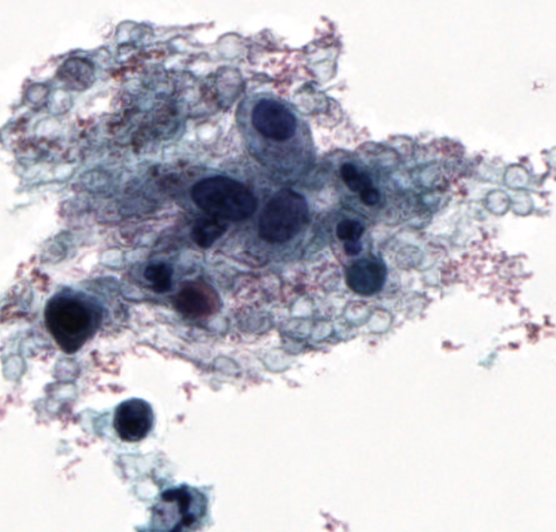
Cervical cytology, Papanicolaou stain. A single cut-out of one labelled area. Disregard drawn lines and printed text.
{"finding": "squamous cell carcinoma", "category": "epithelial cell abnormality, squamous"}